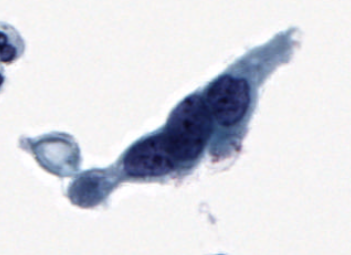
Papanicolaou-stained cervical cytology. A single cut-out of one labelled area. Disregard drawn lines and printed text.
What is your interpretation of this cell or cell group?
Interpretation: atypical squamous cells, cannot exclude HSIL (ASC-H).